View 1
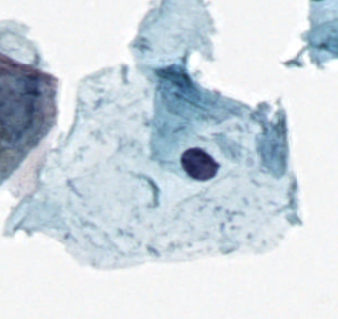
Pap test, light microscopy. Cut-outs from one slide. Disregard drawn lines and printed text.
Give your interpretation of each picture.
Seen here: intermediate squamous cell(s) (category: normal cellular component).
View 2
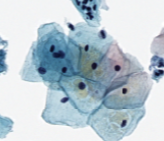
Interpretation: intermediate squamous cell(s).
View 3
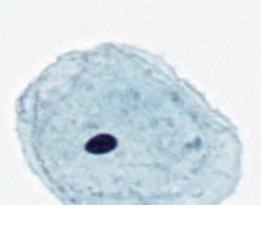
Read as intermediate squamous cell(s).
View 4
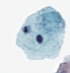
Seen here: intermediate squamous cell(s) (category: normal cellular component).
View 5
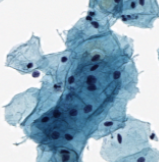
Intermediate squamous cell(s). Category: normal cellular component.